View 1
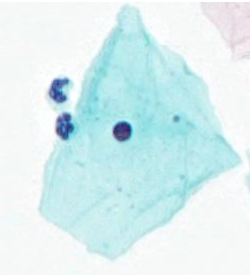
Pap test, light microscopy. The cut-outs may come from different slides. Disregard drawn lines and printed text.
Superficial squamous cell(s). Category: normal cellular component.
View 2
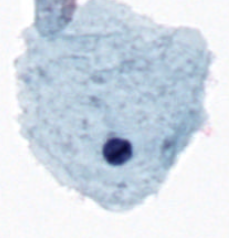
Superficial squamous cell(s). Category: normal cellular component.
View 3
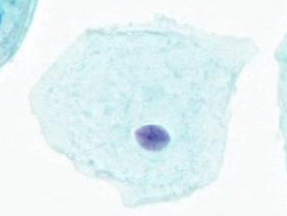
This shows intermediate squamous cell(s).
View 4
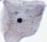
Superficial squamous cell(s).
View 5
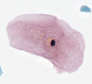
Superficial squamous cell(s). Category: normal cellular component.
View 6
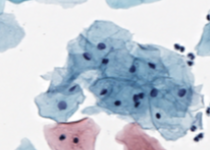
This shows intermediate squamous cell(s).
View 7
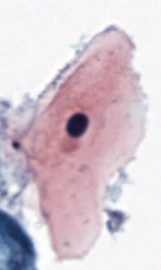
Superficial squamous cell(s).
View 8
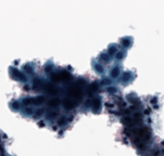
Parabasal cell(s).